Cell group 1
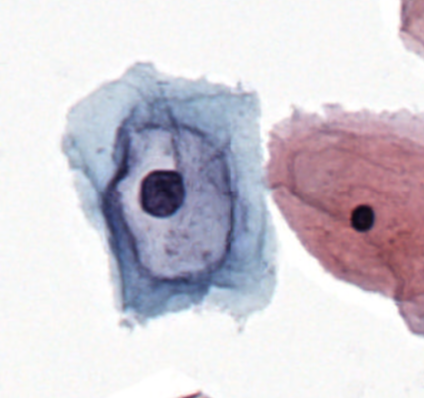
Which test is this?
Papanicolaou-stained cervical cytology.
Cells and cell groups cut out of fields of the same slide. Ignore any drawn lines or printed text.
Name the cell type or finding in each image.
Read as LSIL.
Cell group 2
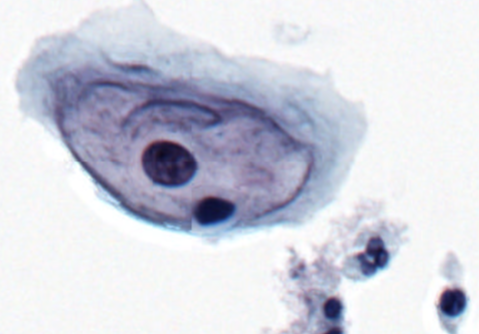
LSIL.
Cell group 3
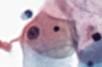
Interpretation: ASC-US.
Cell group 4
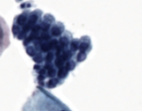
Read as endocervical cell(s).
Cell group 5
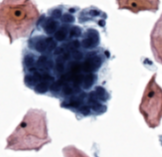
This shows endocervical cell(s).
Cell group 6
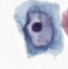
The finding here is LSIL.
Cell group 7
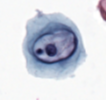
LSIL.
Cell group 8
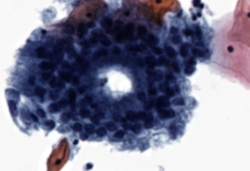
This shows endocervical cell(s).